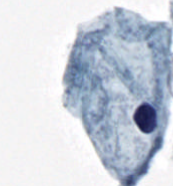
Gynecologic cytology (Pap test).
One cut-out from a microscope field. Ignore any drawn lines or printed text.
Intermediate squamous cell(s).